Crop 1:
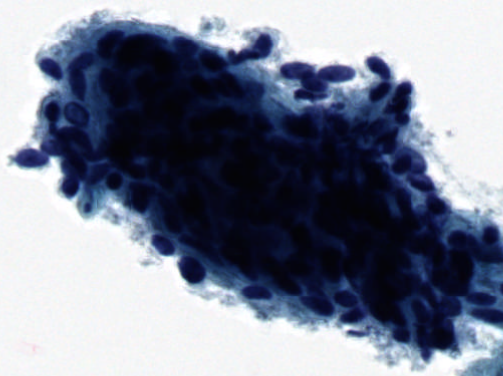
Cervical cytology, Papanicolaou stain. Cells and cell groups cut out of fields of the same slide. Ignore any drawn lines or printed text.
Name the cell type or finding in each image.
Parabasal cell(s).
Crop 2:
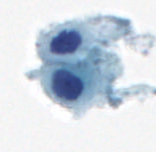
This shows parabasal cell(s).
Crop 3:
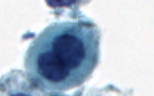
Parabasal cell(s).
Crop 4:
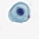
Seen here: parabasal cell(s) (category: normal cellular component).
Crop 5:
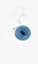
The finding here is parabasal cell(s).